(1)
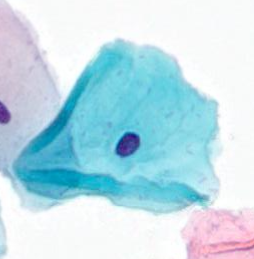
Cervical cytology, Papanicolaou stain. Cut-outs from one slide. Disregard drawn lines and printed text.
Finding: superficial squamous cell(s)
Category: normal cellular component
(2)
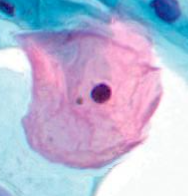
Finding: superficial squamous cell(s)
Category: normal cellular component
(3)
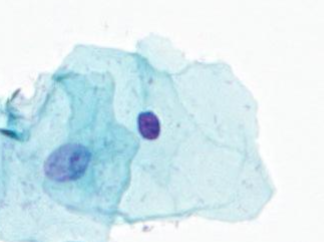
Finding: superficial squamous cell(s)
Category: normal cellular component
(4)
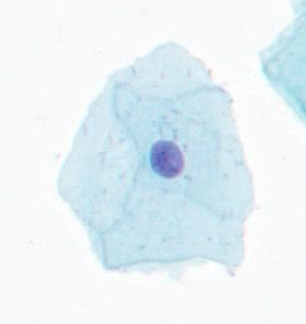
Finding: intermediate squamous cell(s)
Category: normal cellular component
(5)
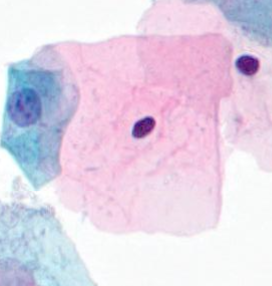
Finding: superficial squamous cell(s)
Category: normal cellular component
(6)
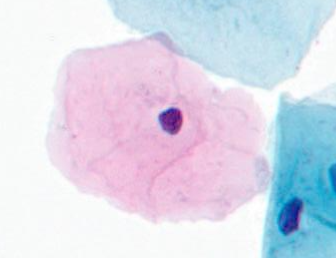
Finding: superficial squamous cell(s)
Category: normal cellular component
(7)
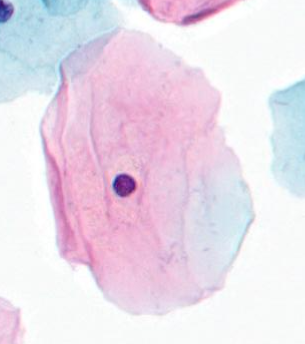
Finding: superficial squamous cell(s)
Category: normal cellular component
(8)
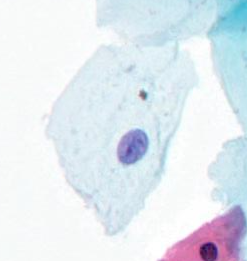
Finding: intermediate squamous cell(s)
Category: normal cellular component